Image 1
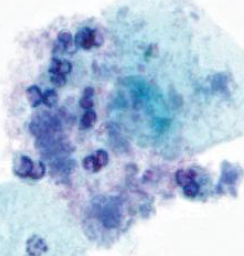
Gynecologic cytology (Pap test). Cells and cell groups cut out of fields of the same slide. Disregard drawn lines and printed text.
Shift in flora suggestive of bacterial vaginosis.
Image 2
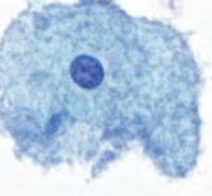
Interpretation: shift in flora suggestive of bacterial vaginosis.